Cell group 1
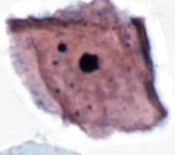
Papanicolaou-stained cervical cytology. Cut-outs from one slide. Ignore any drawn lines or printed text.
Finding: superficial squamous cell(s)
Category: normal cellular component
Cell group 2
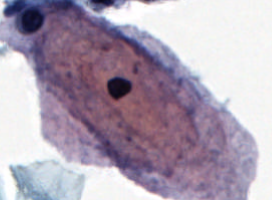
Finding: superficial squamous cell(s)
Category: normal cellular component
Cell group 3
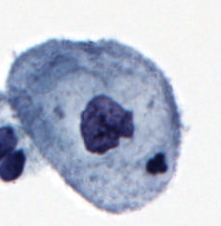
Finding: low-grade squamous intraepithelial lesion (LSIL)
Category: epithelial cell abnormality, squamous
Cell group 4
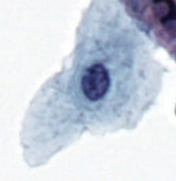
Finding: intermediate squamous cell(s)
Category: normal cellular component
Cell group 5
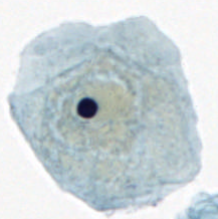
Finding: superficial squamous cell(s)
Category: normal cellular component